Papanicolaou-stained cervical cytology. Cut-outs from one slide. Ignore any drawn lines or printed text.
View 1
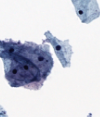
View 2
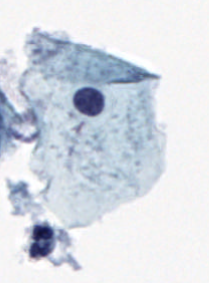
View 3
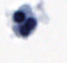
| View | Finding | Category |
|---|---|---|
| 1 | Gardnerella vaginalis (shift in flora suggestive of bacterial vaginosis) | organism |
| 2 | intermediate squamous cell(s) | normal cellular component |
| 3 | neutrophil(s) | - |